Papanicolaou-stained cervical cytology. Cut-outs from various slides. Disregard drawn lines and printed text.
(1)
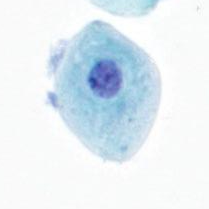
Finding: squamous metaplasia
Category: non-neoplastic finding
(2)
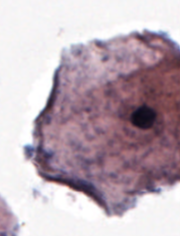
Finding: superficial squamous cell(s)
Category: normal cellular component
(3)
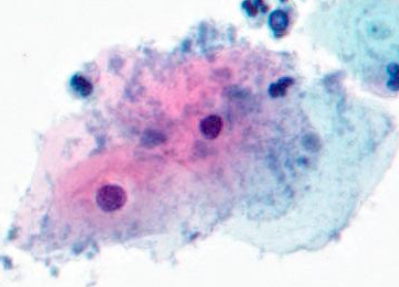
Finding: Gardnerella vaginalis
Category: organism